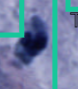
Cervical Pap test under the microscope.
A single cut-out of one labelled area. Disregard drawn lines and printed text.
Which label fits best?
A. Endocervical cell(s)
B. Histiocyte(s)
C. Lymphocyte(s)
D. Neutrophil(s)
D. Neutrophil(s)